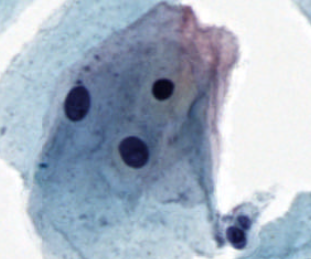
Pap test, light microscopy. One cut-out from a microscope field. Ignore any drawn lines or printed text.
Superficial squamous cell(s). Category: normal cellular component.